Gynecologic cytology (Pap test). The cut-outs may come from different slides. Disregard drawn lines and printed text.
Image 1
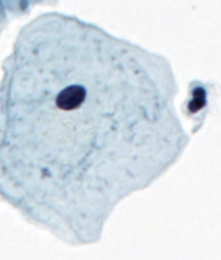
Finding: superficial squamous cell(s)
Category: normal cellular component
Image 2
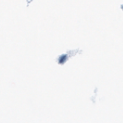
Finding: Trichomonas vaginalis
Category: organism
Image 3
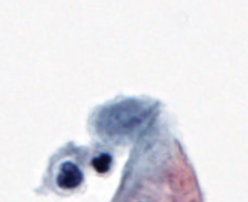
Finding: Trichomonas vaginalis
Category: organism
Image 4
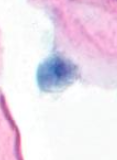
Finding: Trichomonas vaginalis
Category: organism
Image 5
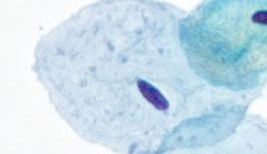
Finding: superficial squamous cell(s)
Category: normal cellular component
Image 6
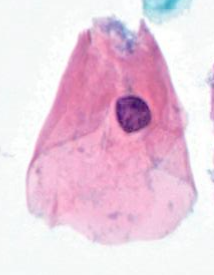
Finding: ASC-US
Category: epithelial cell abnormality, squamous